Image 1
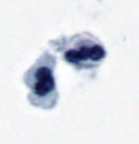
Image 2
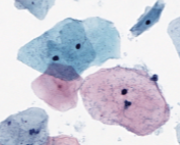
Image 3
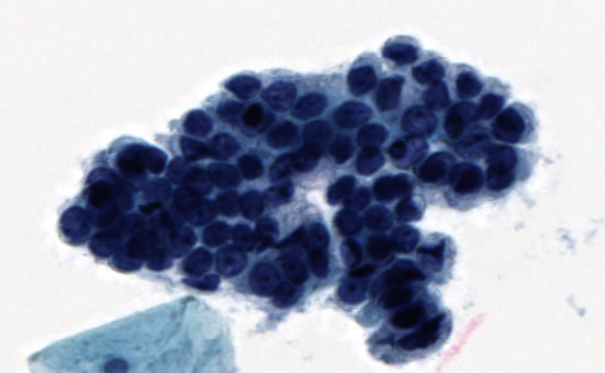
Pap test, light microscopy.
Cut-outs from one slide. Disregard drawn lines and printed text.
Image 1: neutrophil(s)
Image 2: superficial squamous cell(s)
Image 3: endocervical glandular cell(s)